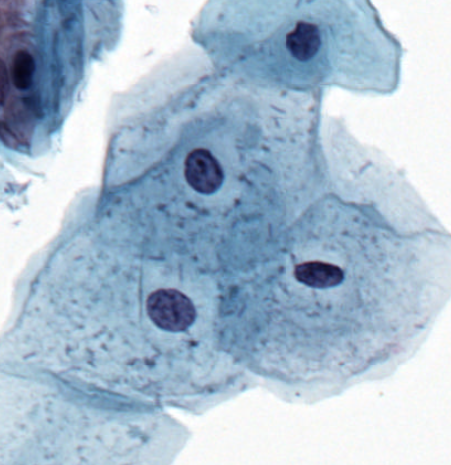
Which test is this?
Papanicolaou-stained cervical cytology.
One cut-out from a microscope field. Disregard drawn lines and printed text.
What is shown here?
Read as intermediate squamous cell(s).